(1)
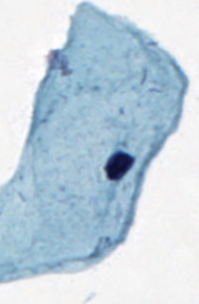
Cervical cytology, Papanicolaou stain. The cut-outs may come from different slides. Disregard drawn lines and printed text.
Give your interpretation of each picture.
The finding here is intermediate squamous cell(s).
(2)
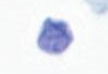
Interpretation: lymphocyte(s).
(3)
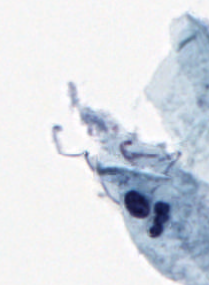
Interpretation: intermediate squamous cell(s).
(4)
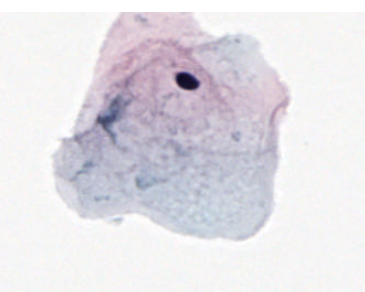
Read as superficial squamous cell(s).